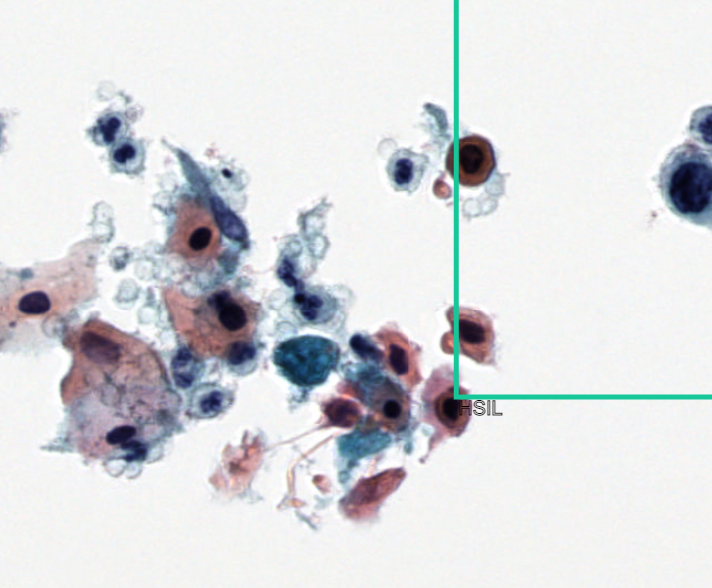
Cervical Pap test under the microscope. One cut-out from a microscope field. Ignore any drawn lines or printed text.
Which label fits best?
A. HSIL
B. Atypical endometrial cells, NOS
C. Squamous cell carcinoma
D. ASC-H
C. Squamous cell carcinoma